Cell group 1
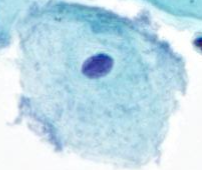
Cervical Pap test under the microscope.
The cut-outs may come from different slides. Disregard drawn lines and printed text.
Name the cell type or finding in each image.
Interpretation: intermediate squamous cell(s).
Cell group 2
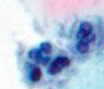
This shows polymorphonuclear neutrophil(s).
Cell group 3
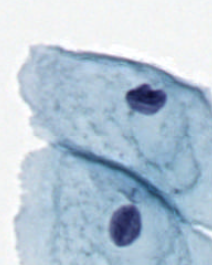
Intermediate squamous cell(s).
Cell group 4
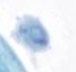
This shows Trichomonas vaginalis.
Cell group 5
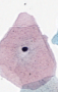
Superficial squamous cell(s).
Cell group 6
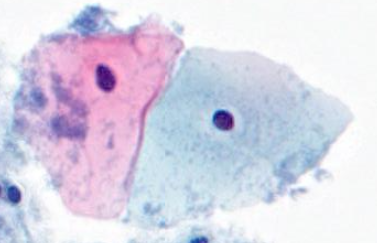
The finding here is superficial squamous cell(s).